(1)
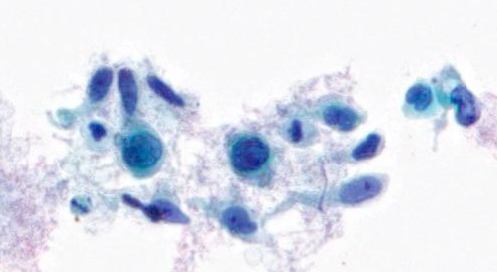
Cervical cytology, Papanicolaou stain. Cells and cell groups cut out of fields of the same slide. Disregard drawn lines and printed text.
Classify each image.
HSIL. Category: epithelial cell abnormality, squamous.
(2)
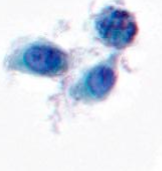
HSIL. Category: epithelial cell abnormality, squamous.
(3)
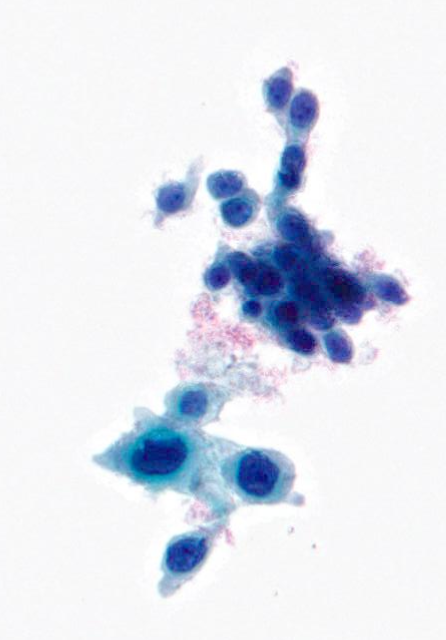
This shows HSIL.
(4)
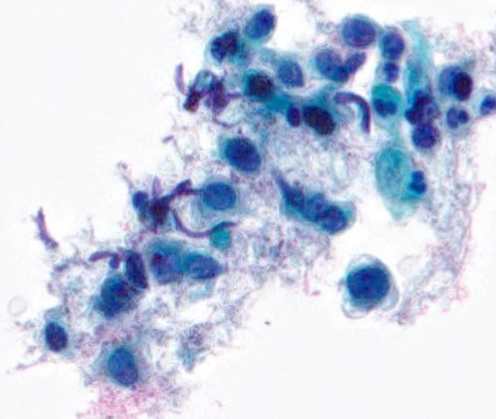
Seen here: HSIL (category: epithelial cell abnormality, squamous).
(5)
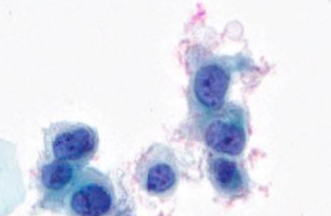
Read as HSIL.
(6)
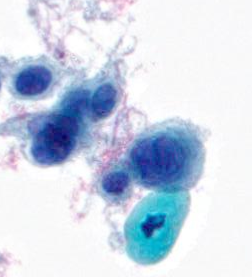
Interpretation: HSIL.
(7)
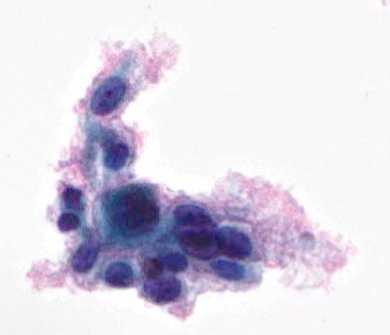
This shows squamous cell carcinoma (SCC).
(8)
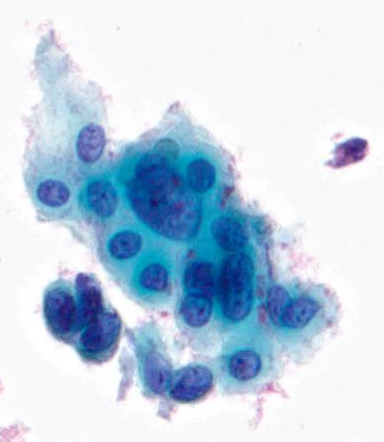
Read as HSIL.